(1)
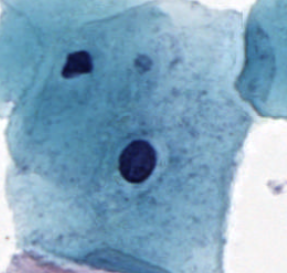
Pap test, light microscopy.
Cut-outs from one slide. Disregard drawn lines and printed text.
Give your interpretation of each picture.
The finding here is intermediate squamous cell(s).
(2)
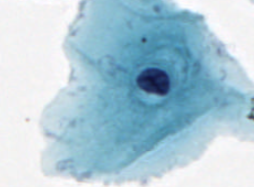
Intermediate squamous cell(s).
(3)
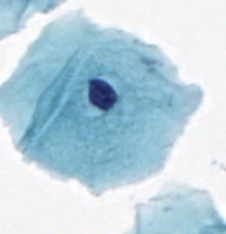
Read as intermediate squamous cell(s).
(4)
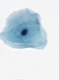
Read as intermediate squamous cell(s).